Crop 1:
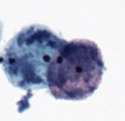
Cervical Pap test under the microscope.
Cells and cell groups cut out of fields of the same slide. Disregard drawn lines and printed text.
Finding: shift in flora suggestive of bacterial vaginosis
Category: organism
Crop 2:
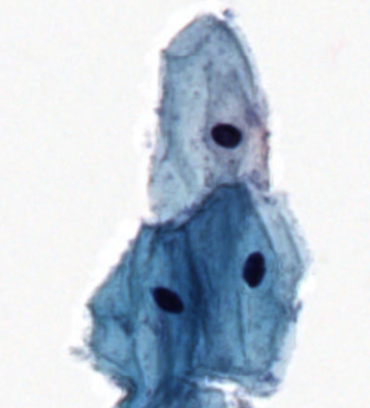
Finding: superficial squamous cell(s)
Category: normal cellular component
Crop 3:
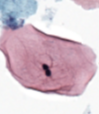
Finding: superficial squamous cell(s)
Category: normal cellular component
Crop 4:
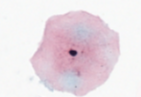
Finding: superficial squamous cell(s)
Category: normal cellular component
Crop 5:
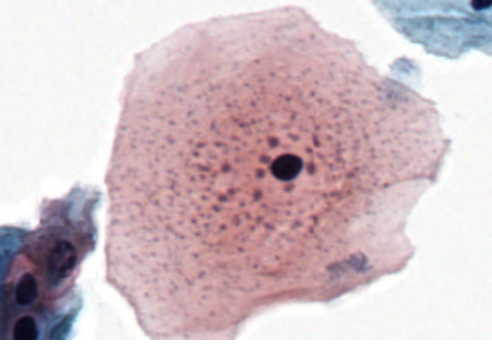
Finding: superficial squamous cell(s)
Category: normal cellular component
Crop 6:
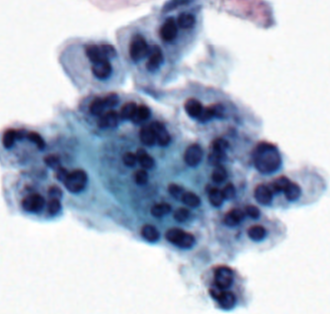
Finding: neutrophil(s)
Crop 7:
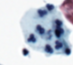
Finding: neutrophil(s)
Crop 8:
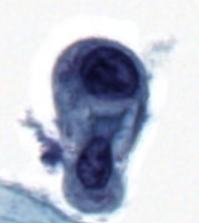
Finding: LSIL
Category: epithelial cell abnormality, squamous